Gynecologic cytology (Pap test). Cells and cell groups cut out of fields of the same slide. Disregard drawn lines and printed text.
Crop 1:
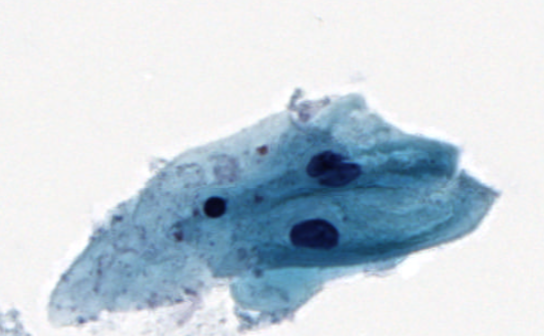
Interpretation: intermediate squamous cell(s).
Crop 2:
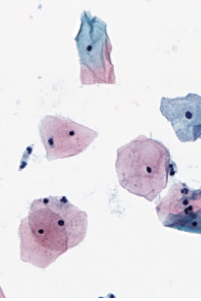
The finding here is superficial squamous cell(s).
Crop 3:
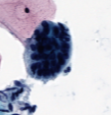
Endocervical glandular cell(s). Category: normal cellular component.
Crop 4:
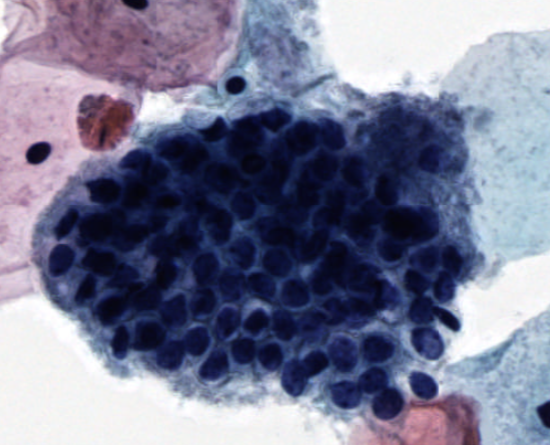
Read as endocervical glandular cell(s).
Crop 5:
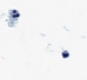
Interpretation: neutrophil(s).